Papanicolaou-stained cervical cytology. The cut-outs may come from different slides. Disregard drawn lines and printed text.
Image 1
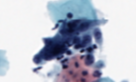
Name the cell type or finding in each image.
The finding here is endocervical glandular cell(s).
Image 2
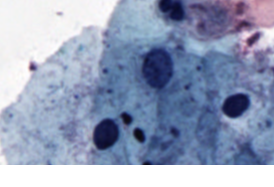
The finding here is intermediate squamous cell(s).
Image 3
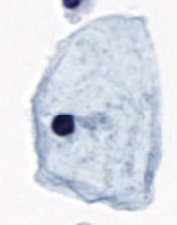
Superficial squamous cell(s).
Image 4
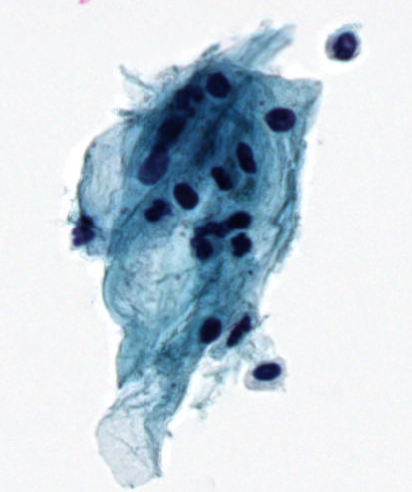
Read as intermediate squamous cell(s).